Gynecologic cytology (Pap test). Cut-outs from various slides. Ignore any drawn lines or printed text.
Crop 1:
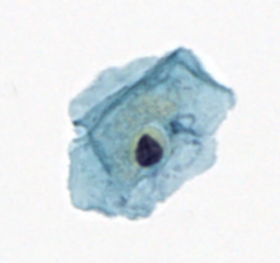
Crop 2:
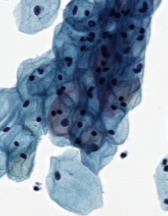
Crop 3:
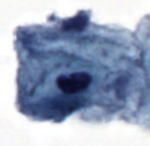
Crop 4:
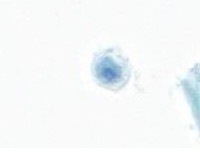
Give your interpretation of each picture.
Crop 1: intermediate squamous cell(s)
Crop 2: intermediate squamous cell(s)
Crop 3: intermediate squamous cell(s)
Crop 4: Trichomonas vaginalis